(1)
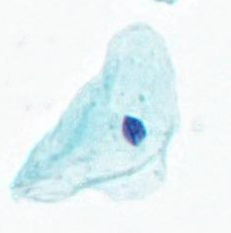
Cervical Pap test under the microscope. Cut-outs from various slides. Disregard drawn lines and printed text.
{"finding": "intermediate squamous cell(s)", "category": "normal cellular component"}
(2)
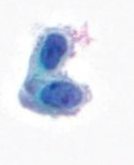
{"finding": "HSIL", "category": "epithelial cell abnormality, squamous"}
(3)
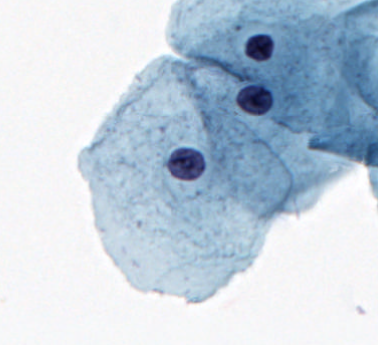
{"finding": "intermediate squamous cell(s)", "category": "normal cellular component"}
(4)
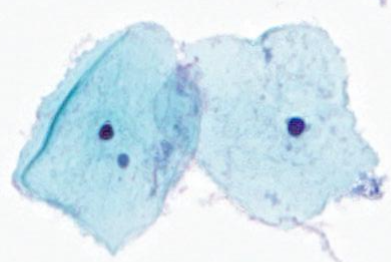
{"finding": "superficial squamous cell(s)", "category": "normal cellular component"}